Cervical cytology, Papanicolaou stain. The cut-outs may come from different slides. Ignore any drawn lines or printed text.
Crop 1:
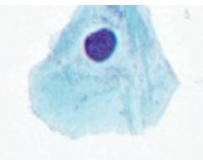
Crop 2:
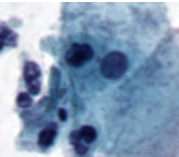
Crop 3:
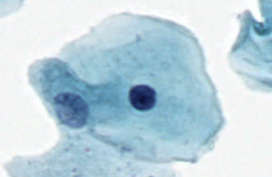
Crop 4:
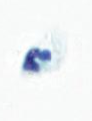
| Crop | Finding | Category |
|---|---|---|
| 1 | intermediate squamous cell(s) | normal cellular component |
| 2 | intermediate squamous cell(s) | normal cellular component |
| 3 | intermediate squamous cell(s) | normal cellular component |
| 4 | polymorphonuclear neutrophil(s) | - |